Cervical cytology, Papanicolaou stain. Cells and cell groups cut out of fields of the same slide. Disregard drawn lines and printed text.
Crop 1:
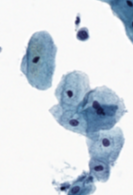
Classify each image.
Intermediate squamous cell(s). Category: normal cellular component.
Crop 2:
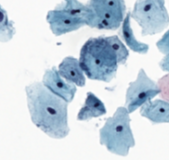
Interpretation: intermediate squamous cell(s).
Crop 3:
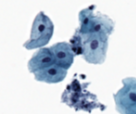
Intermediate squamous cell(s).
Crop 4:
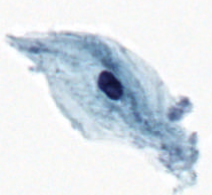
This shows intermediate squamous cell(s).
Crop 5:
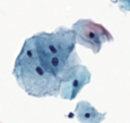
Interpretation: intermediate squamous cell(s).